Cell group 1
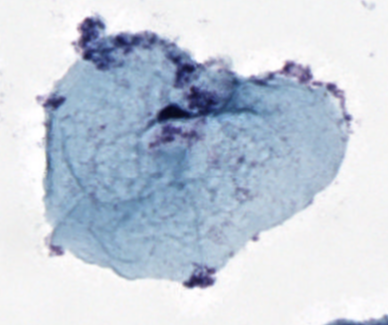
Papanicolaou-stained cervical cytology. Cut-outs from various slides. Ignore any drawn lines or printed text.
Finding: superficial squamous cell(s)
Category: normal cellular component
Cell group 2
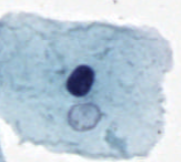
Finding: intermediate squamous cell(s)
Category: normal cellular component
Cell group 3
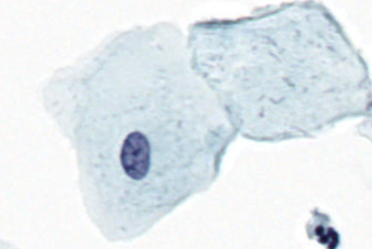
Finding: intermediate squamous cell(s)
Category: normal cellular component
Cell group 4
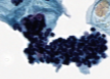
Finding: polymorphonuclear neutrophil(s)